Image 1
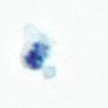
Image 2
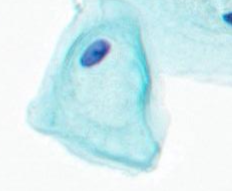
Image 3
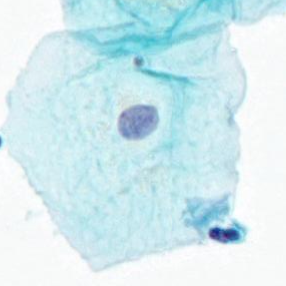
Gynecologic cytology (Pap test).
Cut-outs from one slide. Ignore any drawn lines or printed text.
Image 1: neutrophil(s)
Image 2: intermediate squamous cell(s)
Image 3: intermediate squamous cell(s)